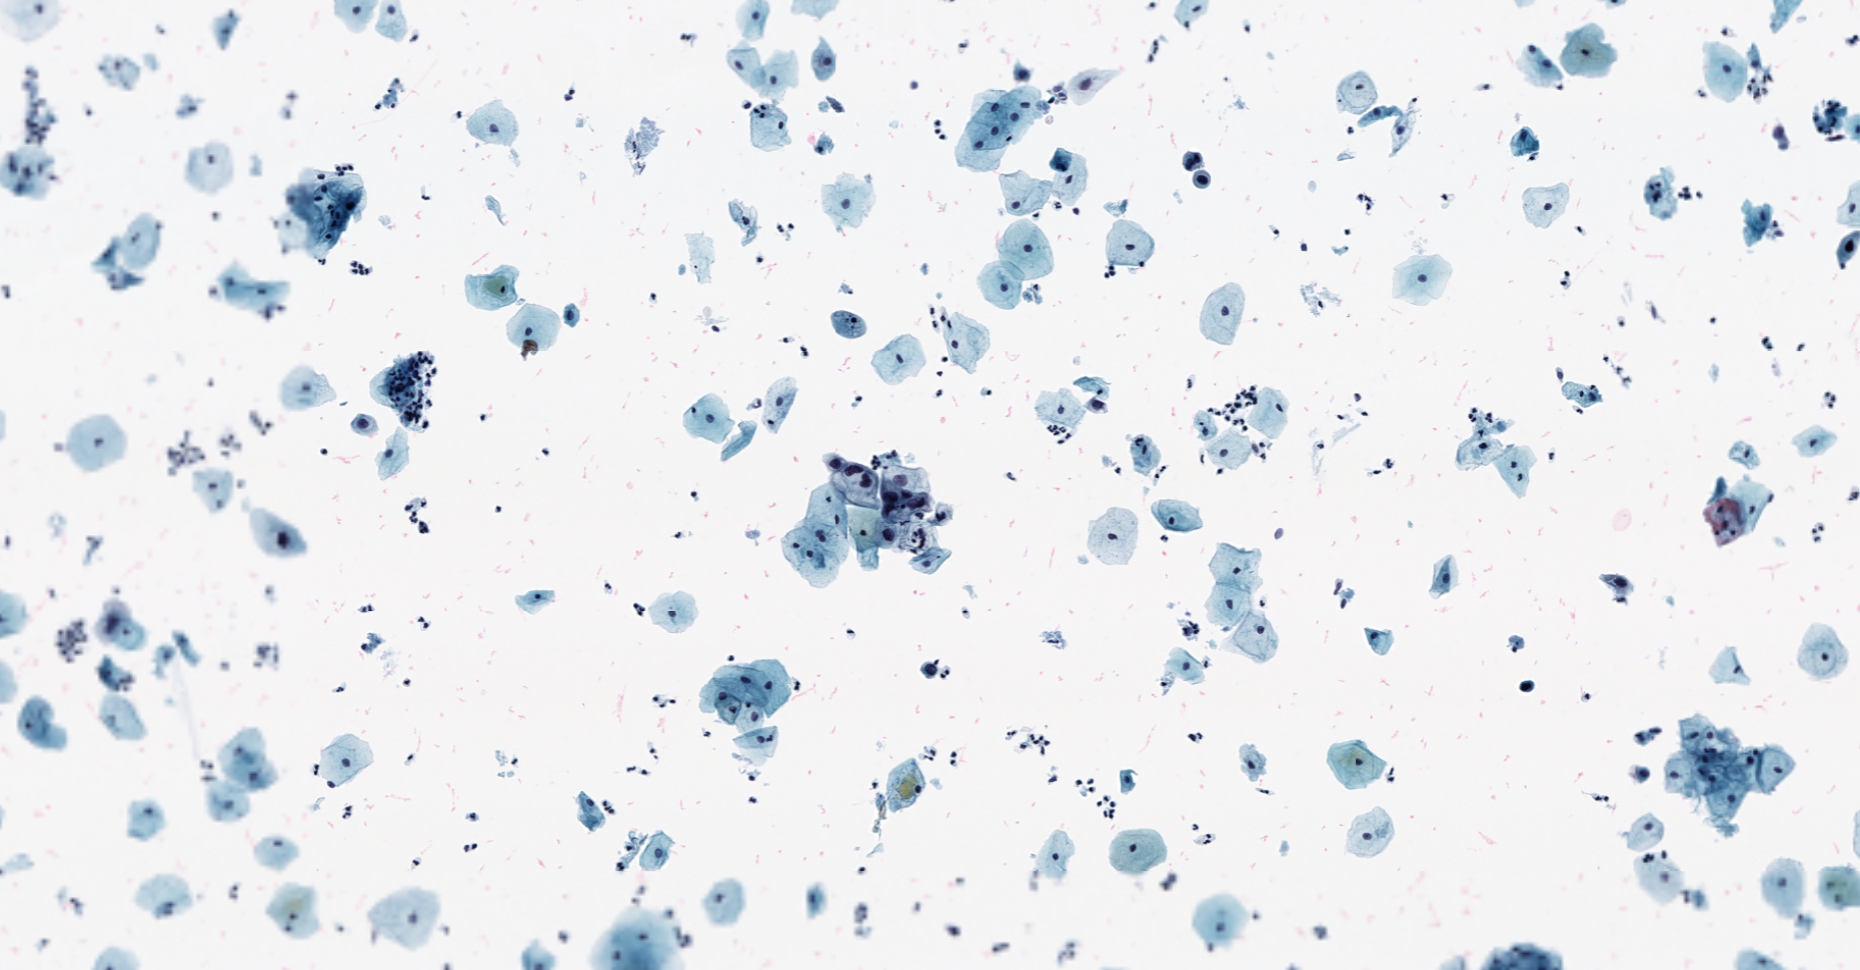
Pap test, light microscopy.
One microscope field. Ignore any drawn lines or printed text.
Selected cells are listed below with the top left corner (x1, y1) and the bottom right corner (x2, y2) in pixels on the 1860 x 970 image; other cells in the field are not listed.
- x1=807, y1=436, x2=961, y2=562: LSIL